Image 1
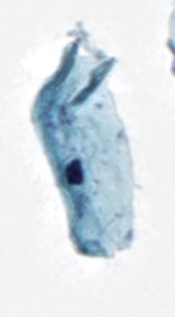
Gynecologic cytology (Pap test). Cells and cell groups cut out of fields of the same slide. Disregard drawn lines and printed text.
{"finding": "superficial squamous cell(s)", "category": "normal cellular component"}
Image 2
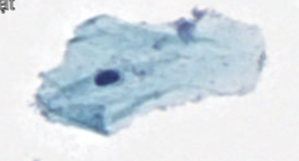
{"finding": "superficial squamous cell(s)", "category": "normal cellular component"}
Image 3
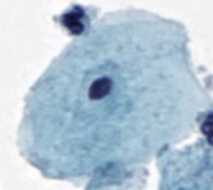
{"finding": "superficial squamous cell(s)", "category": "normal cellular component"}